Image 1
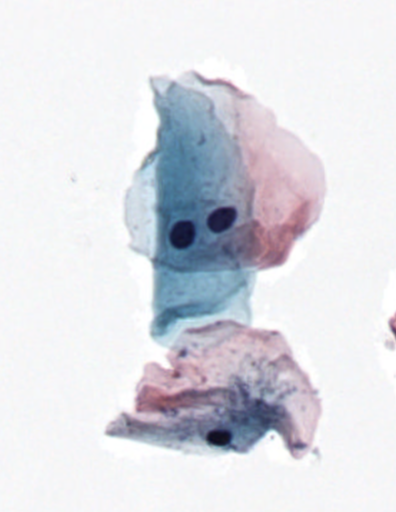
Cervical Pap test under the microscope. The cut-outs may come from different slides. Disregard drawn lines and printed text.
Superficial squamous cell(s). Category: normal cellular component.
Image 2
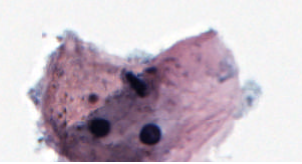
The finding here is superficial squamous cell(s).
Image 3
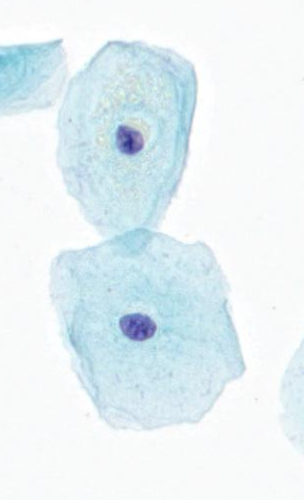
The finding here is intermediate squamous cell(s).
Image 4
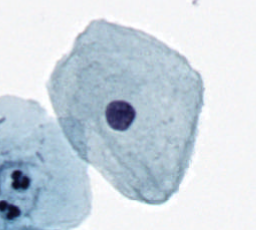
This shows intermediate squamous cell(s).